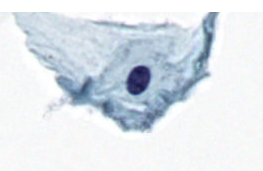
Gynecologic cytology (Pap test).
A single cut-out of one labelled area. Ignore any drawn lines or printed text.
The finding here is intermediate squamous cell(s).